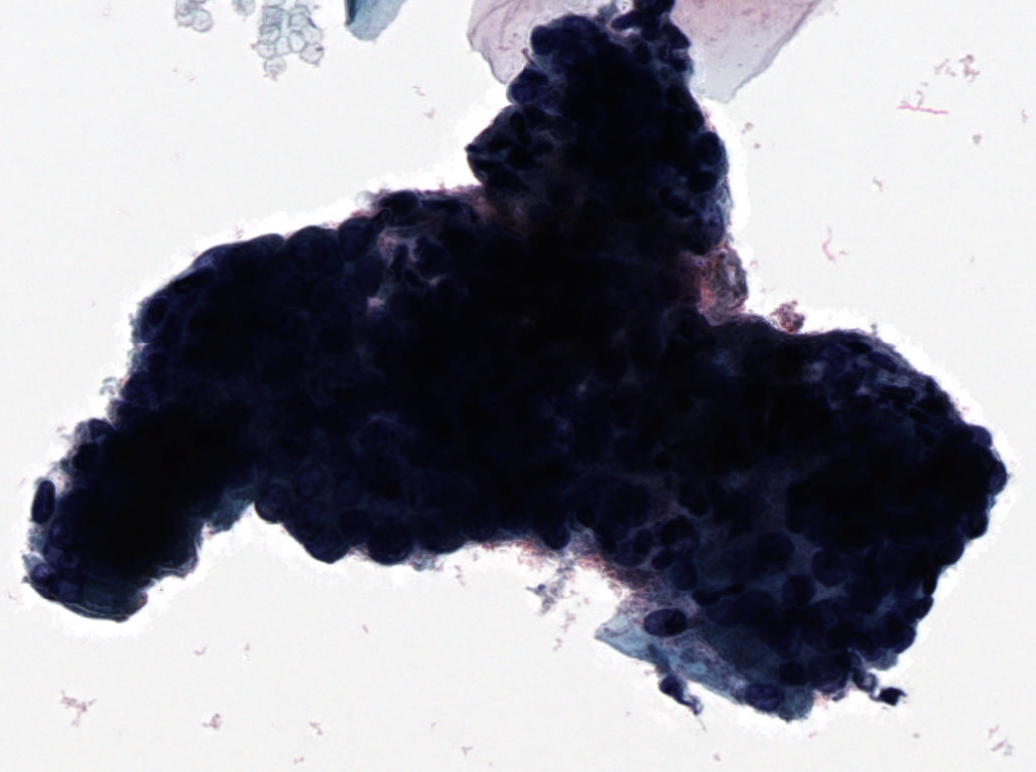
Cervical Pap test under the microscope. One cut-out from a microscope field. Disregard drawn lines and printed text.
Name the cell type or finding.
Endometrial cells.